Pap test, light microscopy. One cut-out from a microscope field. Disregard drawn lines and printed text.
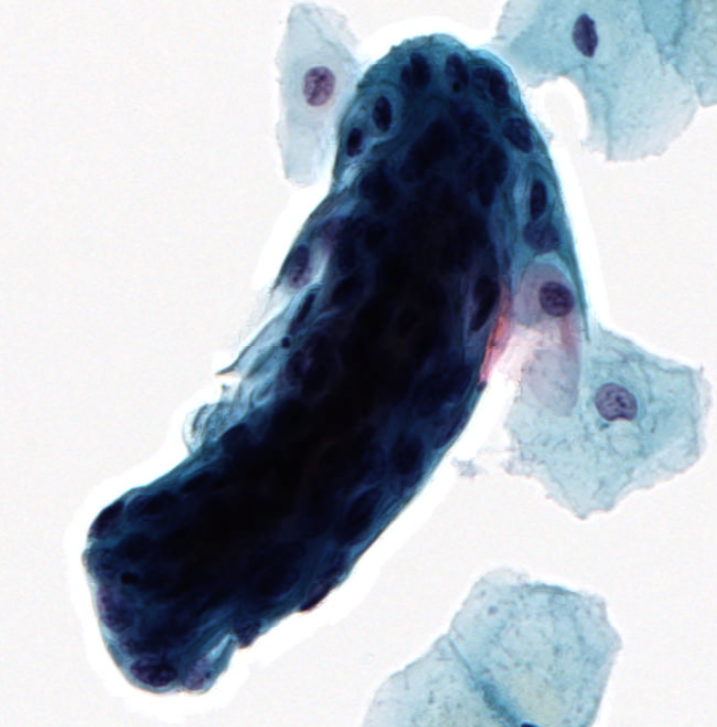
Finding: ASC-H
Category: epithelial cell abnormality, squamous